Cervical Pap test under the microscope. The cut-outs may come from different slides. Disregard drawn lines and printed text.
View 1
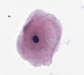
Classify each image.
The finding here is superficial squamous cell(s).
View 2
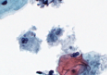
Trichomonas vaginalis.
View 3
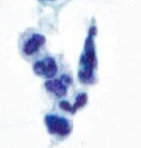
Read as polymorphonuclear neutrophil(s).
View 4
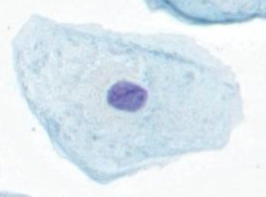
Intermediate squamous cell(s). Category: normal cellular component.